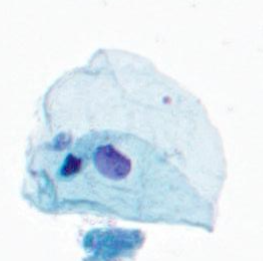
Pap test, light microscopy.
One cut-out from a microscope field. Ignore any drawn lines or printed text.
Atypical squamous cells of undetermined significance (ASC-US).